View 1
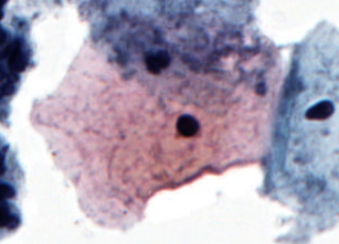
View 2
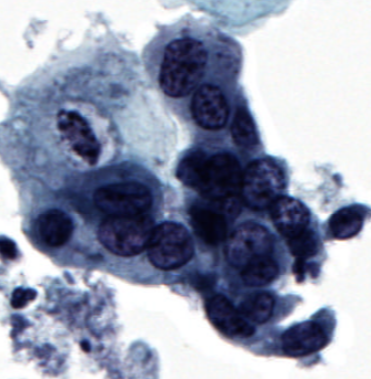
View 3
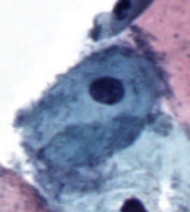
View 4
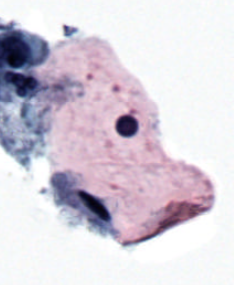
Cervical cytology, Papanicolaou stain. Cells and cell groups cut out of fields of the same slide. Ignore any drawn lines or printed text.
{"view_1": "superficial squamous cell(s)", "view_2": "HSIL", "view_3": "intermediate squamous cell(s)", "view_4": "superficial squamous cell(s)"}